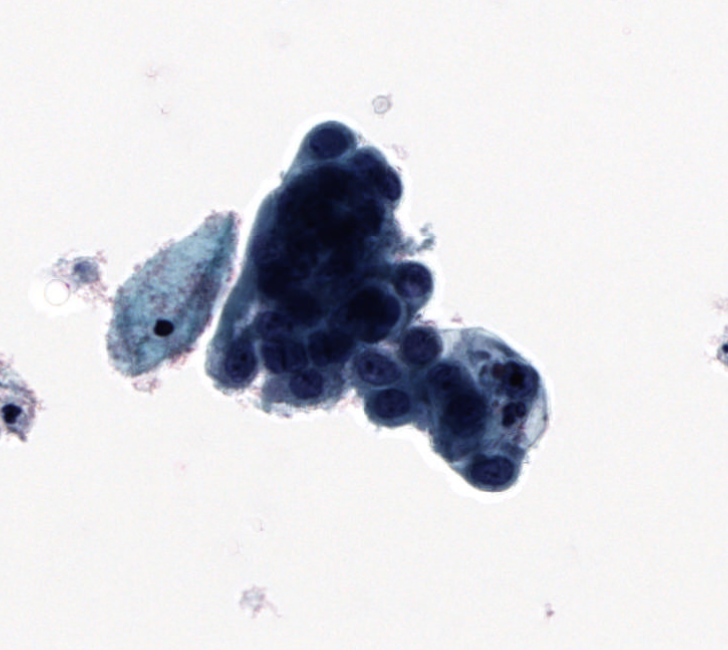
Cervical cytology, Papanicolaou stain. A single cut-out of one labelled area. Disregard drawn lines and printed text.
{"finding": "endocervical cell(s)", "category": "normal cellular component"}